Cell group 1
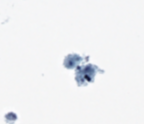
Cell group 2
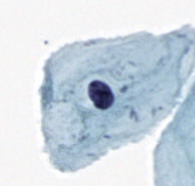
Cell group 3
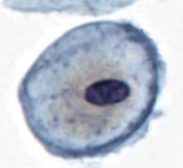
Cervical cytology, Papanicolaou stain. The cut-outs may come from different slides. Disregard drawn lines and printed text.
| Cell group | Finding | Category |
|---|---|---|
| 1 | Trichomonas vaginalis | organism |
| 2 | intermediate squamous cell(s) | normal cellular component |
| 3 | squamous cell(s) with a perinuclear halo | - |